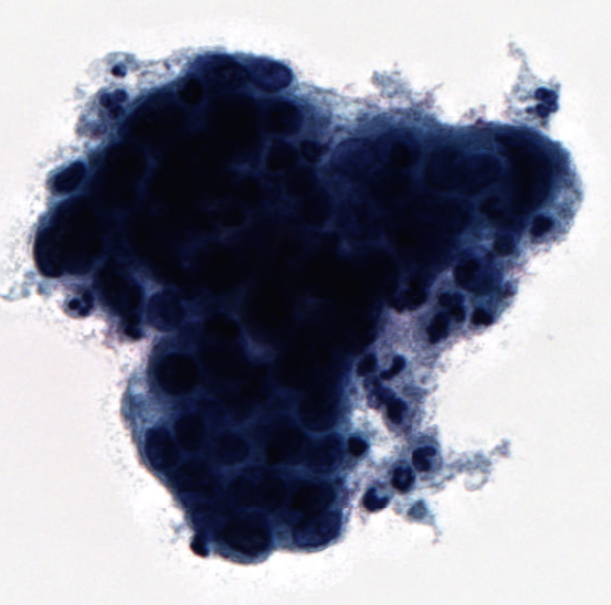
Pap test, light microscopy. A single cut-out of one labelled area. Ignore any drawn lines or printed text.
ASC-H. Category: epithelial cell abnormality, squamous.